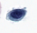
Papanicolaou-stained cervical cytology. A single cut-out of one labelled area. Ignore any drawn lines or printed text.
This shows atypical squamous cells, cannot exclude HSIL (ASC-H).